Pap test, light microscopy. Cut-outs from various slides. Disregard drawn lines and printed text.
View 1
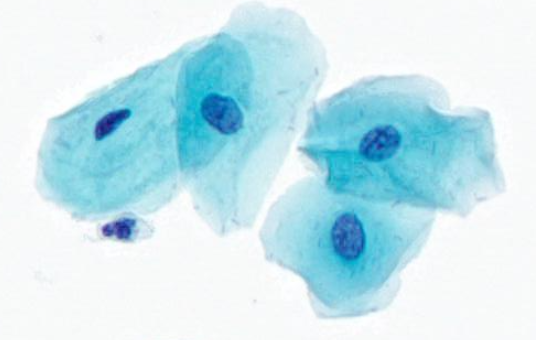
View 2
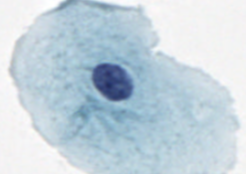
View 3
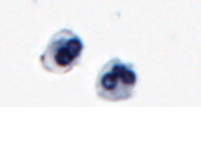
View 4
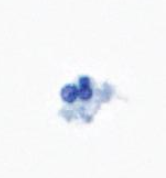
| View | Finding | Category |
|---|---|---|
| 1 | intermediate squamous cell(s) | normal cellular component |
| 2 | intermediate squamous cell(s) | normal cellular component |
| 3 | neutrophil(s) | - |
| 4 | neutrophil(s) | - |